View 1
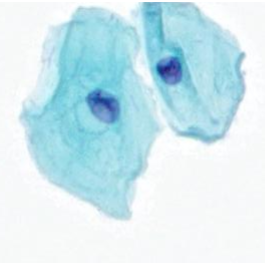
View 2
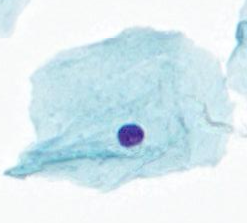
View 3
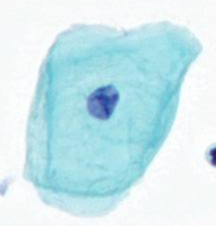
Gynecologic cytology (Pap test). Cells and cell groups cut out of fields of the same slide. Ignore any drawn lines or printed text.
{"view_1": "intermediate squamous cell(s)", "view_2": "superficial squamous cell(s)", "view_3": "intermediate squamous cell(s)"}